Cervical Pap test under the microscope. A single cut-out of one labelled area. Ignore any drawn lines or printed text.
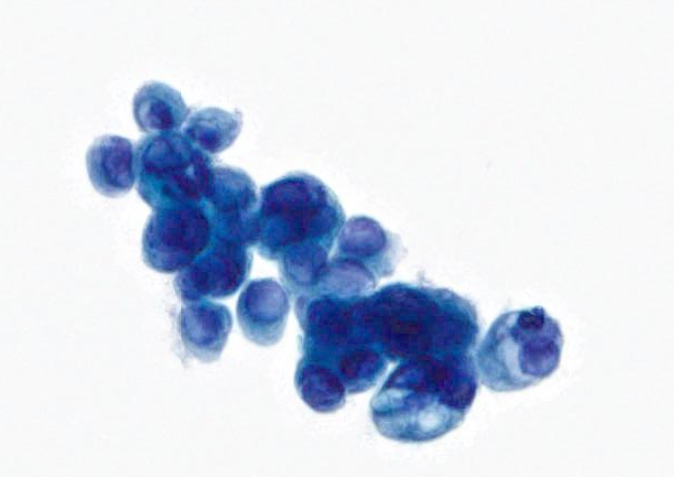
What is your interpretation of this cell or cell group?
Interpretation: HSV-infected cell(s).